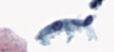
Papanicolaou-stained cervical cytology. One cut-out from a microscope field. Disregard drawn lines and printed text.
Read as endocervical cell(s).